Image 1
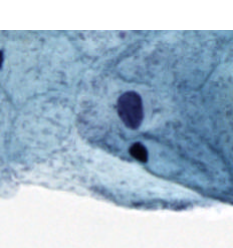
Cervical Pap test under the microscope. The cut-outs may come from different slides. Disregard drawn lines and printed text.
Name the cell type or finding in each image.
Intermediate squamous cell(s).
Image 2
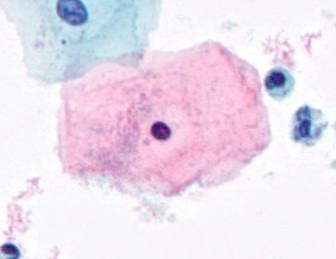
The finding here is superficial squamous cell(s).
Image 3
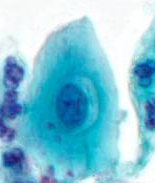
Seen here: intermediate squamous cell(s) (category: normal cellular component).
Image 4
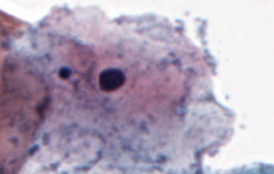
The finding here is superficial squamous cell(s).
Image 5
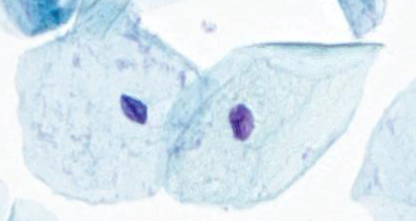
Read as ASC-US.
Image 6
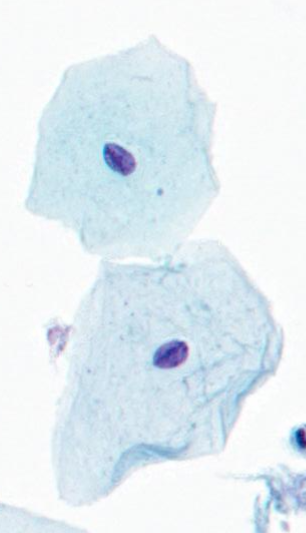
The finding here is intermediate squamous cell(s).
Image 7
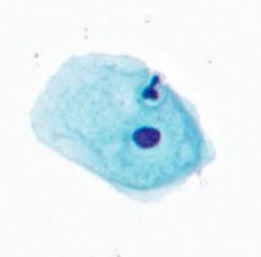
Interpretation: intermediate squamous cell(s).
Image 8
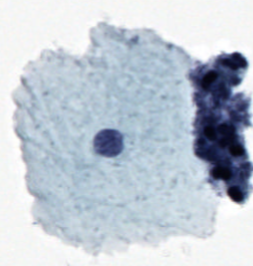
Intermediate squamous cell(s). Category: normal cellular component.